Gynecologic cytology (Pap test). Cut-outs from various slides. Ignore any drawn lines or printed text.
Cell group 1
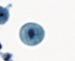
{"finding": "squamous metaplasia", "category": "non-neoplastic finding"}
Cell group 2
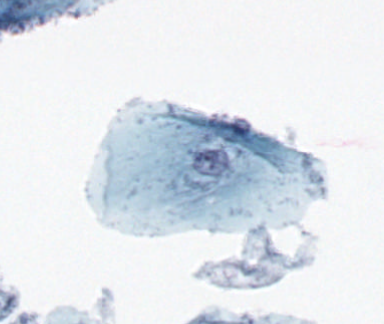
{"finding": "intermediate squamous cell(s)", "category": "normal cellular component"}
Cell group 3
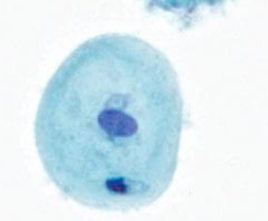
{"finding": "intermediate squamous cell(s)", "category": "normal cellular component"}